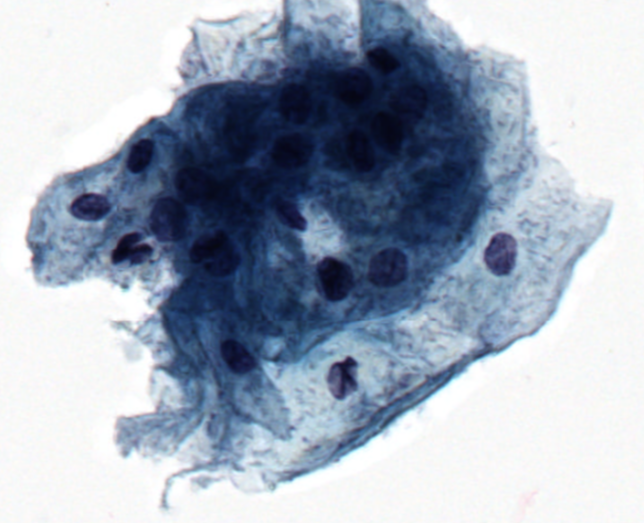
Papanicolaou-stained cervical cytology.
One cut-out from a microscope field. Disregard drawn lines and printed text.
This shows intermediate squamous cell(s).